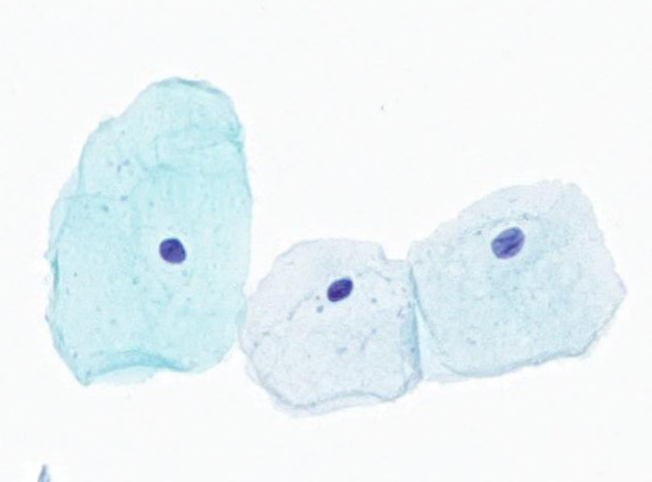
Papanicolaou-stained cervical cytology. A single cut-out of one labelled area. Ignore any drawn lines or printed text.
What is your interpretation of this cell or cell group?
The finding here is superficial squamous cell(s).